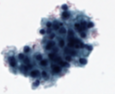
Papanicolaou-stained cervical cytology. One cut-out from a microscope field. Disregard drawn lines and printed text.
The finding here is squamous metaplasia.